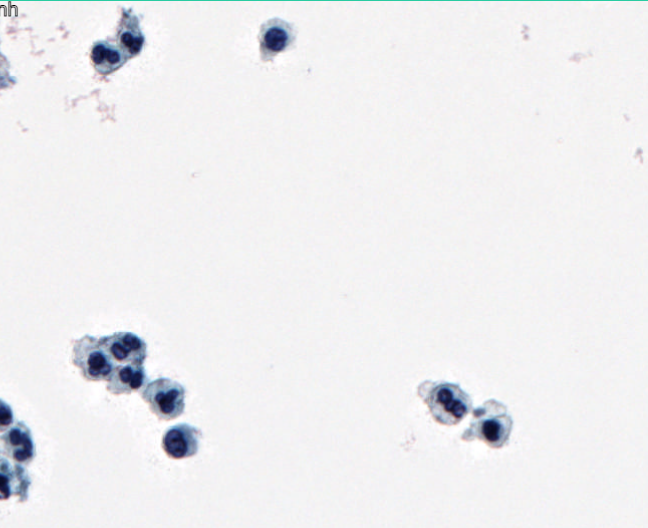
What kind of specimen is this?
Papanicolaou-stained cervical cytology.
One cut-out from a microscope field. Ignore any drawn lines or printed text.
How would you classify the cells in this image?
The finding here is neutrophil(s).